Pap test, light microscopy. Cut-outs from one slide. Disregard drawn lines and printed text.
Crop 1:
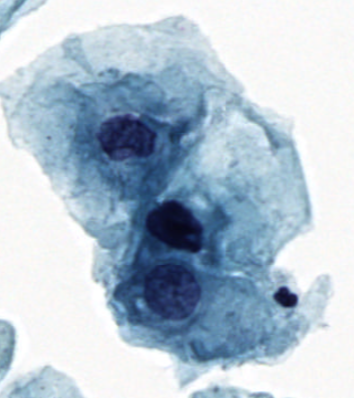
Low-grade squamous intraepithelial lesion (LSIL).
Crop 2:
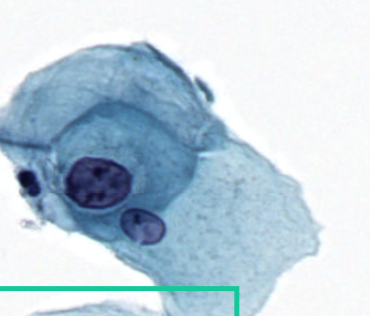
This shows low-grade squamous intraepithelial lesion (LSIL).
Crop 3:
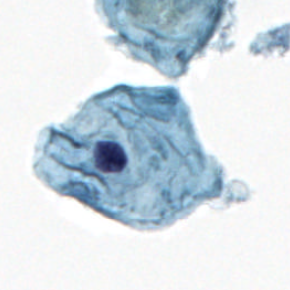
Intermediate squamous cell(s). Category: normal cellular component.
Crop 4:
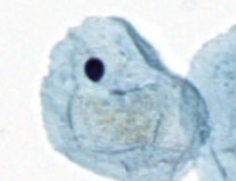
Seen here: superficial squamous cell(s) (category: normal cellular component).
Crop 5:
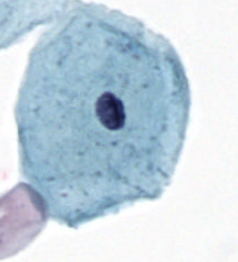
This shows intermediate squamous cell(s).
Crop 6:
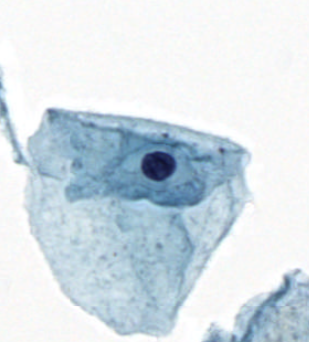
Interpretation: intermediate squamous cell(s).
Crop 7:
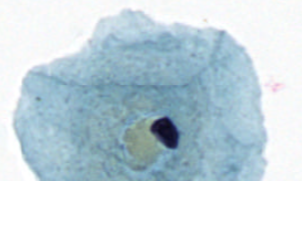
The finding here is superficial squamous cell(s).
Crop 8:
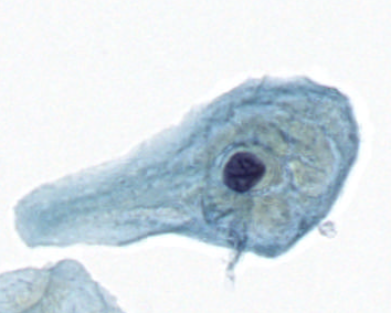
This shows intermediate squamous cell(s).